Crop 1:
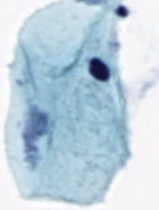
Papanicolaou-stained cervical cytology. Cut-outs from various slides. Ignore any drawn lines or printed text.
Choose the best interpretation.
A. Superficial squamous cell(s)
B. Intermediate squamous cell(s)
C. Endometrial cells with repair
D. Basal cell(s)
A. Superficial squamous cell(s)
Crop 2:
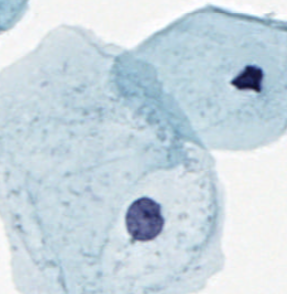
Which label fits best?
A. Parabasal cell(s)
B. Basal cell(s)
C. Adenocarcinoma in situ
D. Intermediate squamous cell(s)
D. Intermediate squamous cell(s)